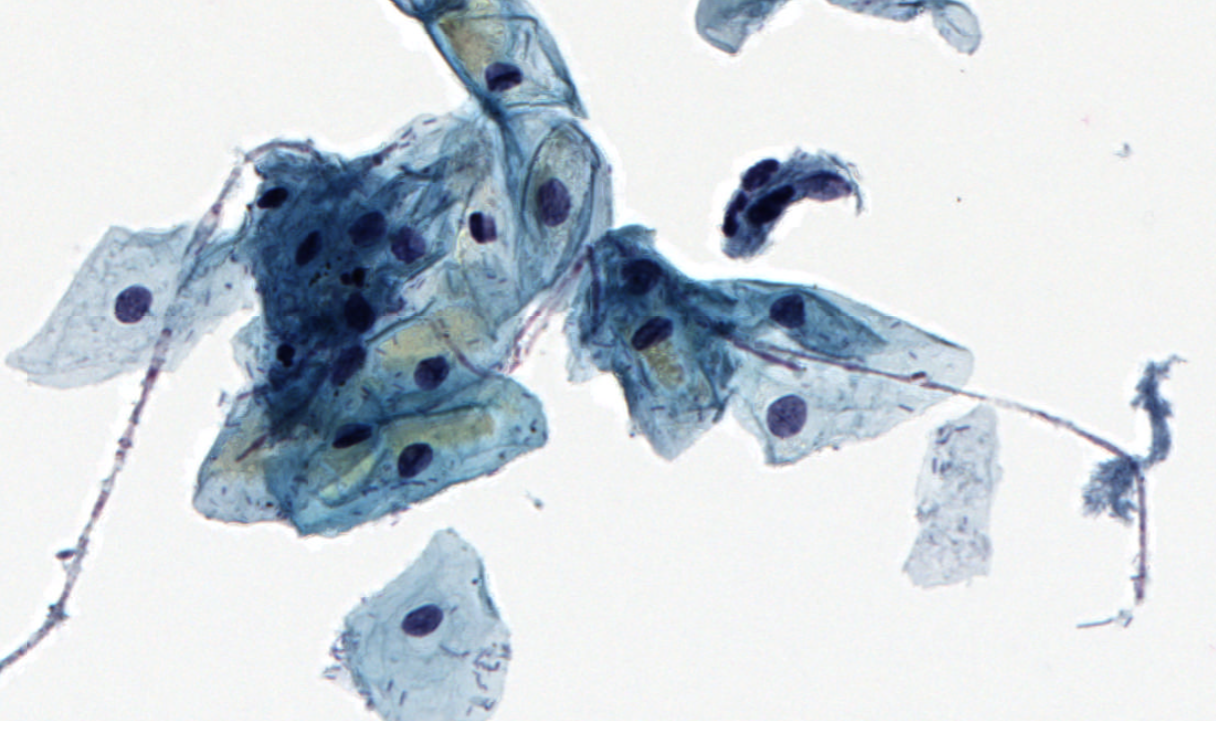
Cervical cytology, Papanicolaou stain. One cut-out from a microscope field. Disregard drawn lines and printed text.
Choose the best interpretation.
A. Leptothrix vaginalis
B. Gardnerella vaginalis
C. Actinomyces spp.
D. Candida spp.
D. Candida spp.